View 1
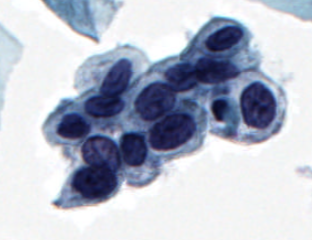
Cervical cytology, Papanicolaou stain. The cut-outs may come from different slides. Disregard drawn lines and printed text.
Finding: HSIL
Category: epithelial cell abnormality, squamous
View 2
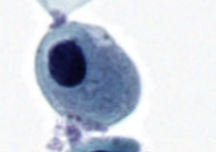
Finding: ASC-H
Category: epithelial cell abnormality, squamous
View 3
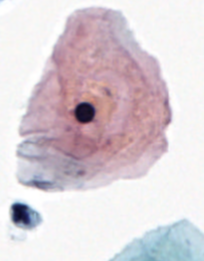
Finding: superficial squamous cell(s)
Category: normal cellular component
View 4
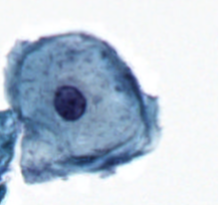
Finding: intermediate squamous cell(s)
Category: normal cellular component
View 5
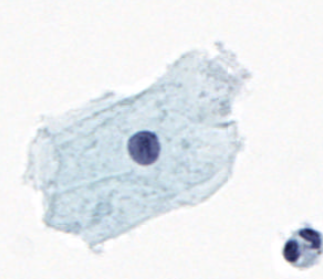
Finding: intermediate squamous cell(s)
Category: normal cellular component
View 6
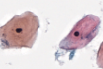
Finding: superficial squamous cell(s)
Category: normal cellular component
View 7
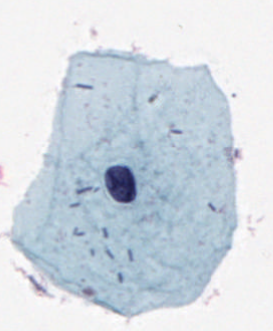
Finding: intermediate squamous cell(s)
Category: normal cellular component
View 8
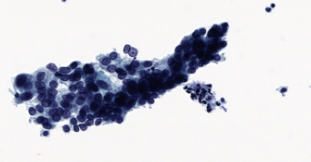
Finding: ASC-H
Category: epithelial cell abnormality, squamous